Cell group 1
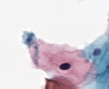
Papanicolaou-stained cervical cytology.
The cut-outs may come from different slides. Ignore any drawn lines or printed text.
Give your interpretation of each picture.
Read as superficial squamous cell(s).
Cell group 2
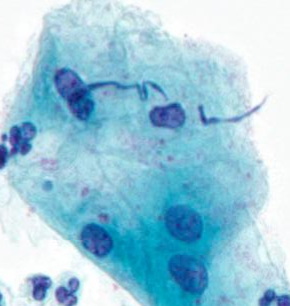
Squamous metaplasia.
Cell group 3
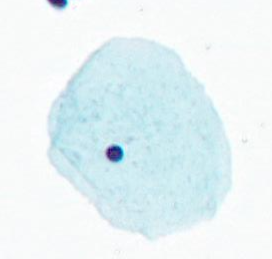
This shows superficial squamous cell(s).
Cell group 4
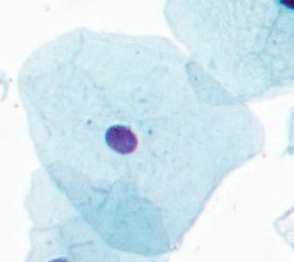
Interpretation: intermediate squamous cell(s).
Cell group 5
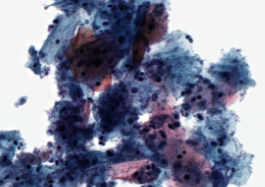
The finding here is shift in flora suggestive of bacterial vaginosis.
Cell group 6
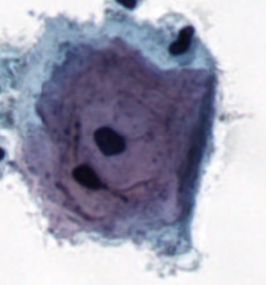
Read as superficial squamous cell(s).
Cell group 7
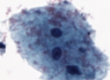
Shift in flora suggestive of bacterial vaginosis. Category: organism.
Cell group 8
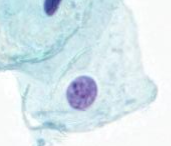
Interpretation: intermediate squamous cell(s).